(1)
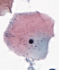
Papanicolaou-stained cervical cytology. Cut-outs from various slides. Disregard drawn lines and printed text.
{"finding": "superficial squamous cell(s)", "category": "normal cellular component"}
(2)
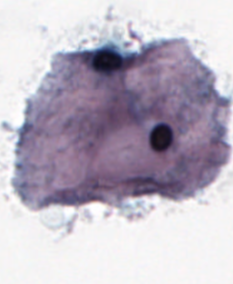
{"finding": "superficial squamous cell(s)", "category": "normal cellular component"}
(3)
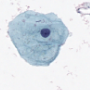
{"finding": "intermediate squamous cell(s)", "category": "normal cellular component"}
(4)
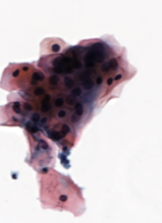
{"finding": "superficial squamous cell(s)", "category": "normal cellular component"}
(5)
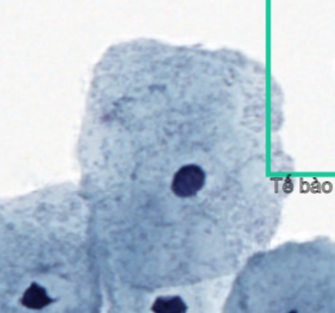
{"finding": "superficial squamous cell(s)", "category": "normal cellular component"}
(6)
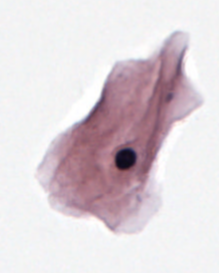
{"finding": "superficial squamous cell(s)", "category": "normal cellular component"}
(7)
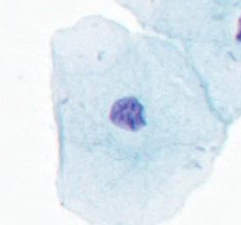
{"finding": "intermediate squamous cell(s)", "category": "normal cellular component"}
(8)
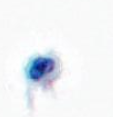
{"finding": "neutrophil(s)"}